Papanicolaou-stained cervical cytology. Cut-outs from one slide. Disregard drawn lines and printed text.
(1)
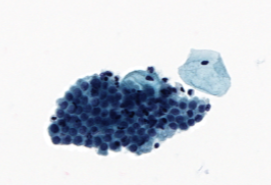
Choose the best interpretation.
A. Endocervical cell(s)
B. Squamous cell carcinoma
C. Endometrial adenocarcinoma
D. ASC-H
A. Endocervical cell(s)
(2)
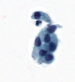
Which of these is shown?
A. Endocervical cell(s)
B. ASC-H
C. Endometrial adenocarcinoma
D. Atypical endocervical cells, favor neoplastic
A. Endocervical cell(s)
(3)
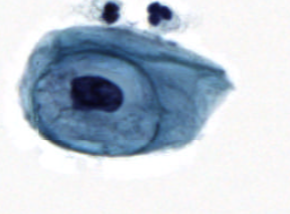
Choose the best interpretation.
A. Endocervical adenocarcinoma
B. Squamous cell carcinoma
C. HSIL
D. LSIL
D. LSIL